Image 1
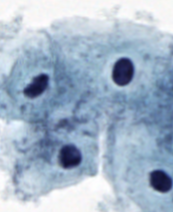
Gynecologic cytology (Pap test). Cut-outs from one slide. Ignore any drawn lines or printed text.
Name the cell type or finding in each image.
Seen here: intermediate squamous cell(s) (category: normal cellular component).
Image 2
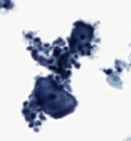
Gardnerella vaginalis (shift in flora suggestive of bacterial vaginosis).
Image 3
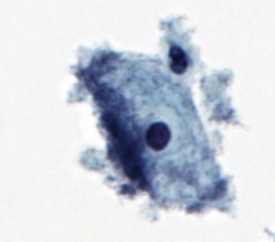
Interpretation: Gardnerella vaginalis (shift in flora suggestive of bacterial vaginosis).
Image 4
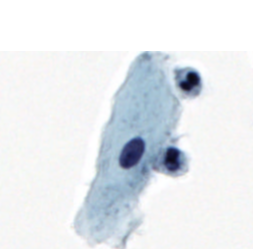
Intermediate squamous cell(s).
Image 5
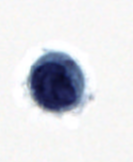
Read as ASC-H.
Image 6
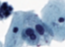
This shows ASC-US.